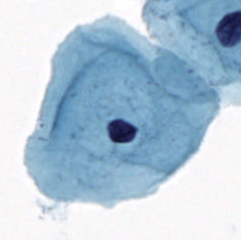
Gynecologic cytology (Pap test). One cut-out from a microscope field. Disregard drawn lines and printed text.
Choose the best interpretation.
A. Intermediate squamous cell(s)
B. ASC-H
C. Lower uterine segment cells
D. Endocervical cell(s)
A. Intermediate squamous cell(s)